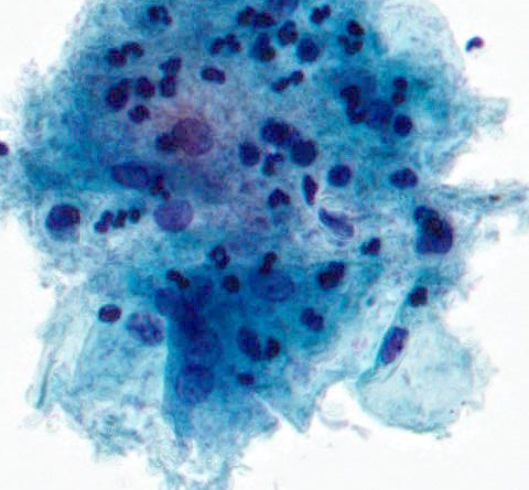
Pap test, light microscopy.
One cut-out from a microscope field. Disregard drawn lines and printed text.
Finding: intermediate squamous cell(s)
Category: normal cellular component